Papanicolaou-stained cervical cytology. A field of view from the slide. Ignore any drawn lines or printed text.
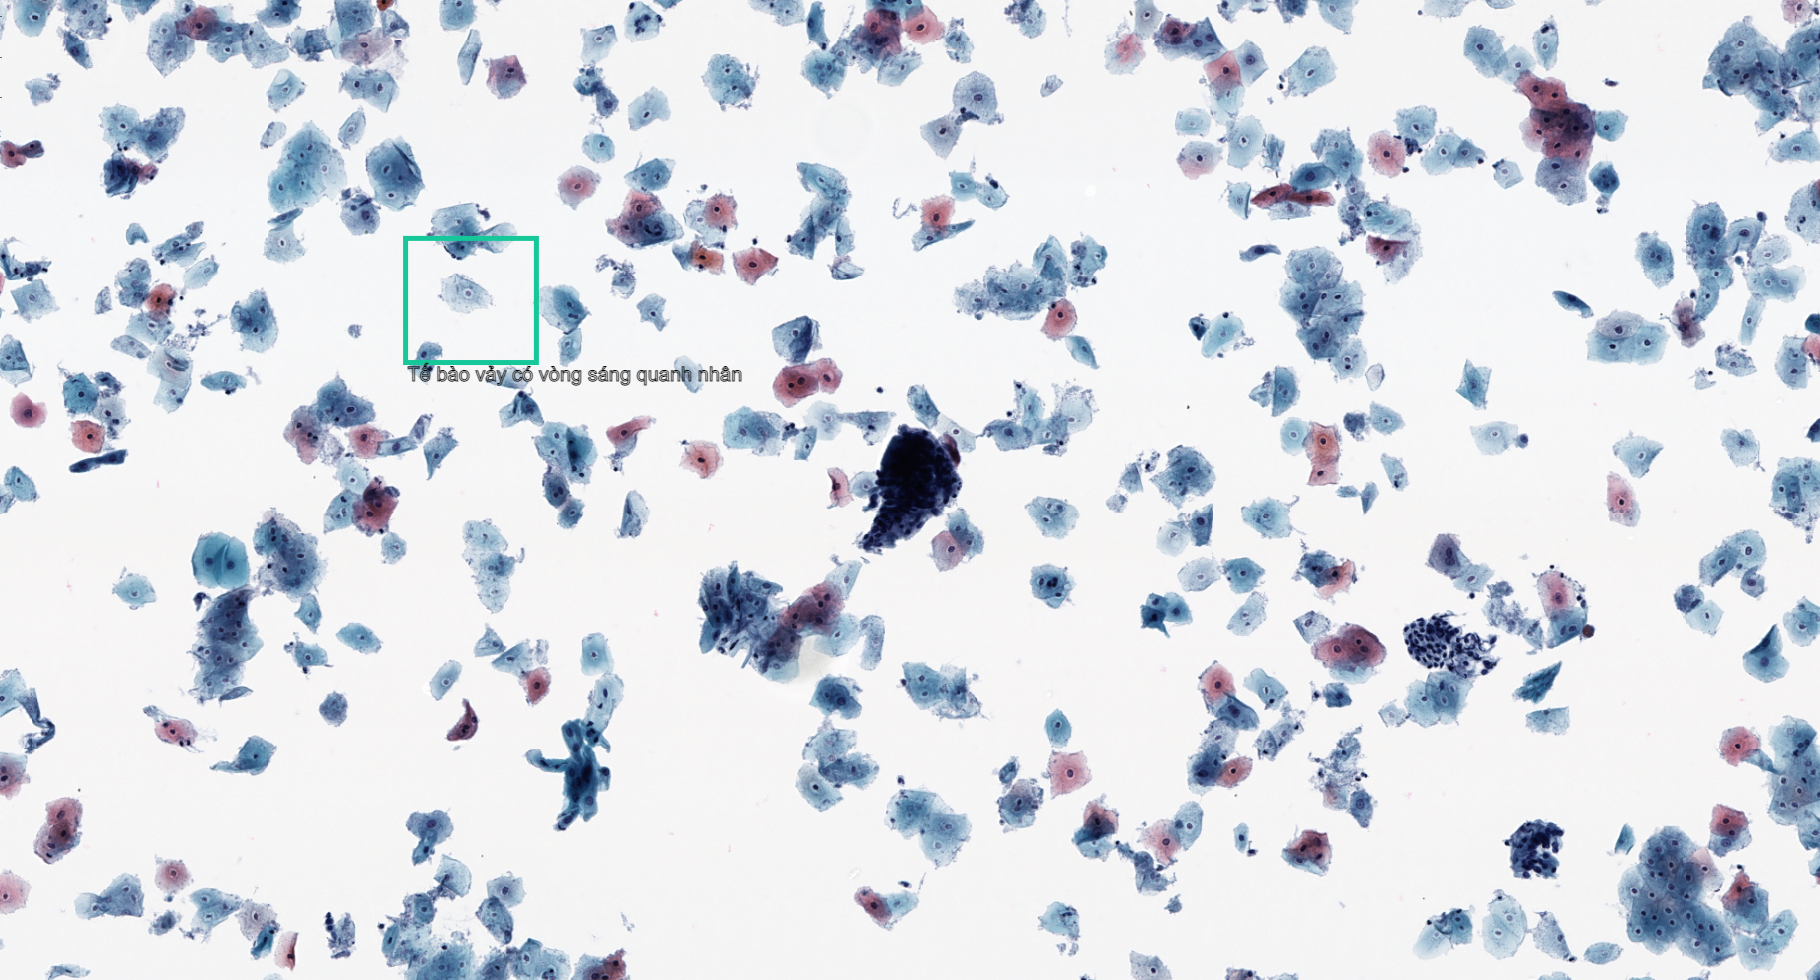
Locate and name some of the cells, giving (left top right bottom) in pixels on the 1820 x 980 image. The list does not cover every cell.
- (406 238 536 363): squamous cell(s) with a perinuclear halo
- (987 455 1115 576): squamous cell(s) with a perinuclear halo
- (1159 536 1246 614): squamous cell(s) with a perinuclear halo
- (1435 387 1558 495): squamous cell(s) with a perinuclear halo
- (1578 801 1774 977): squamous cell(s) with a perinuclear halo